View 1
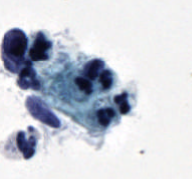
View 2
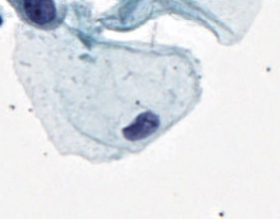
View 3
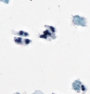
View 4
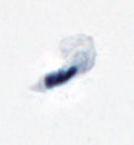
Papanicolaou-stained cervical cytology.
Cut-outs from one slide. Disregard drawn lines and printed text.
View 1: polymorphonuclear neutrophil(s)
View 2: intermediate squamous cell(s)
View 3: polymorphonuclear neutrophil(s)
View 4: polymorphonuclear neutrophil(s)